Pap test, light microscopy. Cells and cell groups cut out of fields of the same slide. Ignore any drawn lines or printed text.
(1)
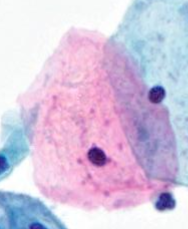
Finding: superficial squamous cell(s)
Category: normal cellular component
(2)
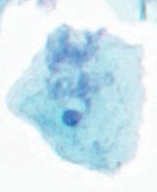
Finding: intermediate squamous cell(s)
Category: normal cellular component
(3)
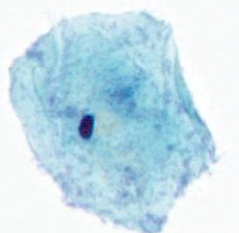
Finding: shift in flora suggestive of bacterial vaginosis
Category: organism
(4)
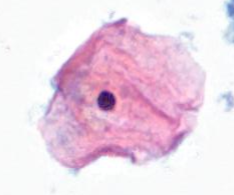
Finding: superficial squamous cell(s)
Category: normal cellular component